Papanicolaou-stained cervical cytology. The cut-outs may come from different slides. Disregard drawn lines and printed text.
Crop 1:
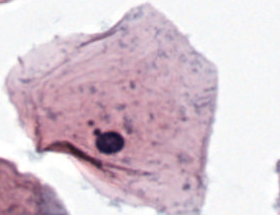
Seen here: superficial squamous cell(s) (category: normal cellular component).
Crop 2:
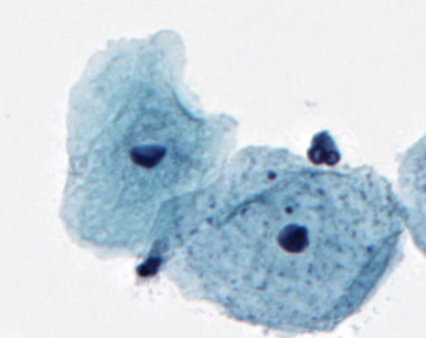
The finding here is intermediate squamous cell(s).